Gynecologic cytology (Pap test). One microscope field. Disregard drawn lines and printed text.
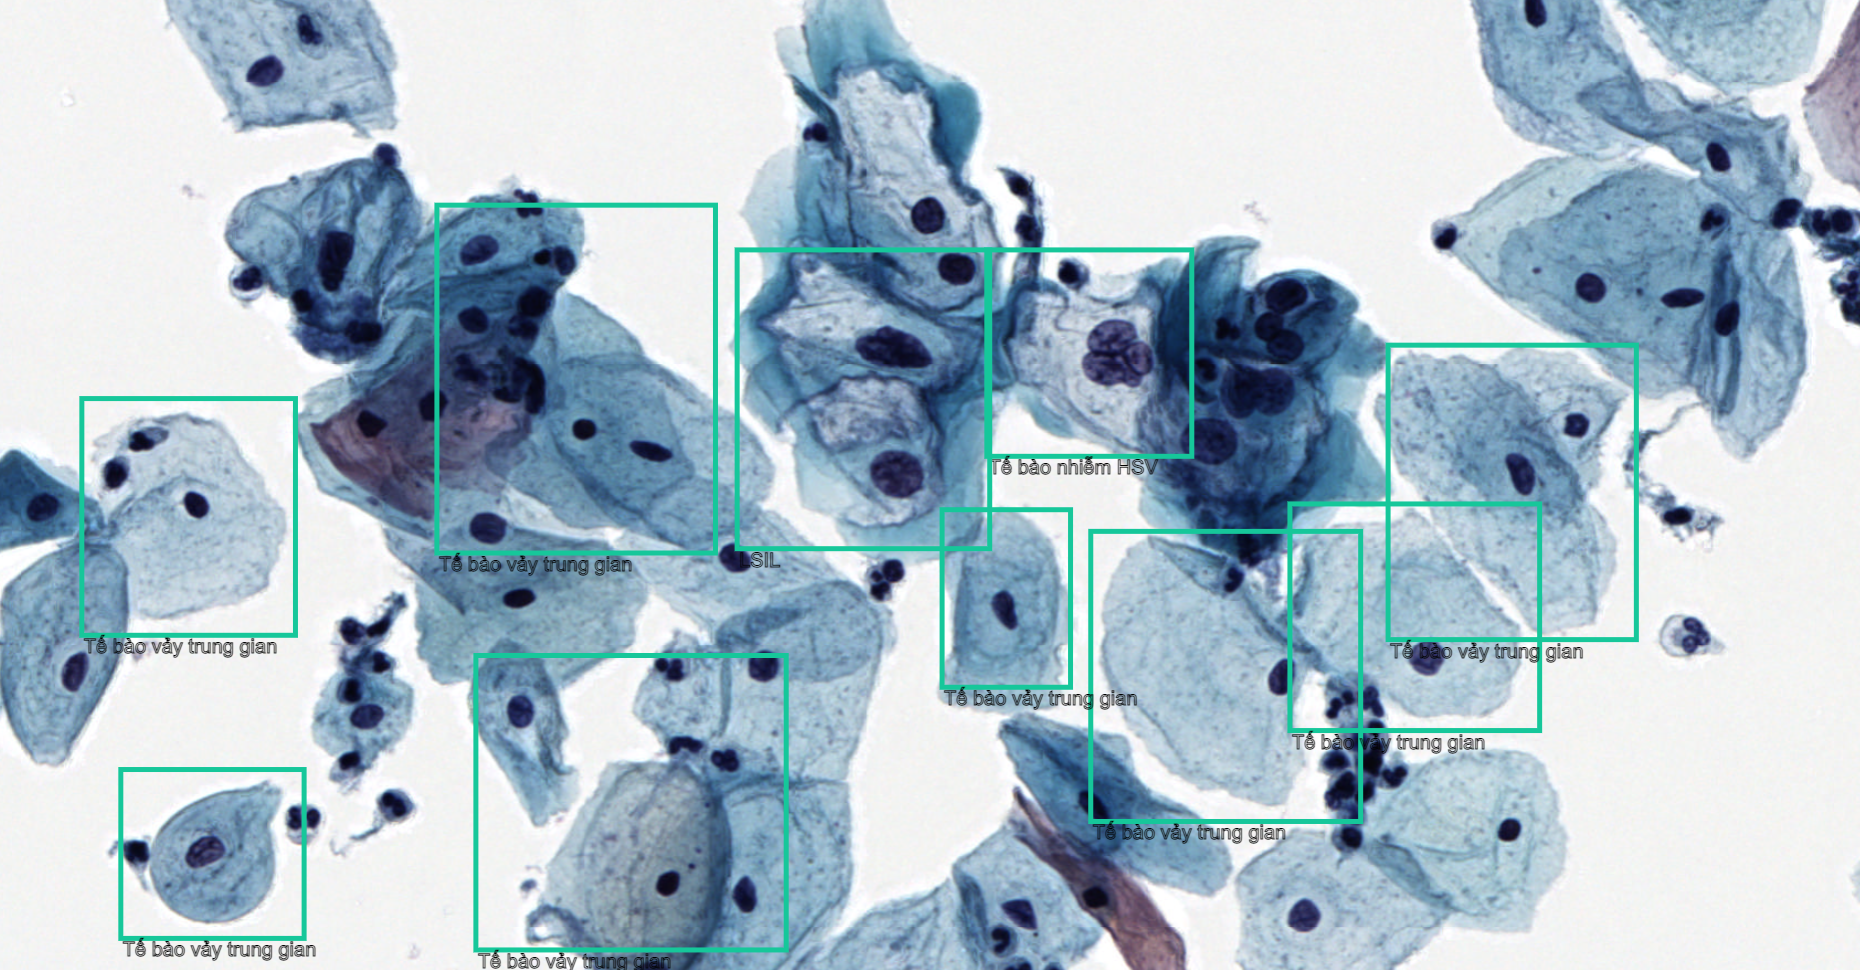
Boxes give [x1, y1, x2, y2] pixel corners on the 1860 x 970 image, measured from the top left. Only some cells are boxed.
1. Intermediate squamous cell(s): [82, 399, 295, 635]
2. Intermediate squamous cell(s): [121, 770, 304, 938]
3. Intermediate squamous cell(s): [437, 205, 715, 553]
4. Intermediate squamous cell(s): [476, 655, 786, 950]
5. Low-grade squamous intraepithelial lesion (LSIL): [737, 250, 990, 549]
6. Intermediate squamous cell(s): [942, 510, 1071, 687]
7. Low-grade squamous intraepithelial lesion (LSIL): [987, 250, 1192, 456]
8. Intermediate squamous cell(s): [1091, 531, 1361, 821]
9. Low-grade squamous intraepithelial lesion (LSIL): [1174, 230, 1353, 511]
10. Intermediate squamous cell(s): [1290, 504, 1540, 731]
11. Intermediate squamous cell(s): [1388, 345, 1636, 640]